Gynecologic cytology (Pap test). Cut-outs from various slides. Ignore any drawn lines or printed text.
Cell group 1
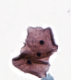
Superficial squamous cell(s). Category: normal cellular component.
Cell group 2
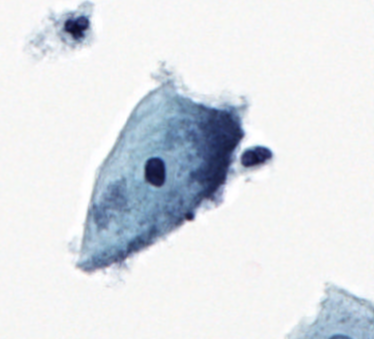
Gardnerella vaginalis.